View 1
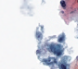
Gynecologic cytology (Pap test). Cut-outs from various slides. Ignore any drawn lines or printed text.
This shows Trichomonas vaginalis.
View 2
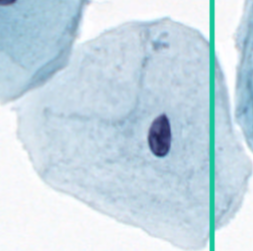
The finding here is intermediate squamous cell(s).
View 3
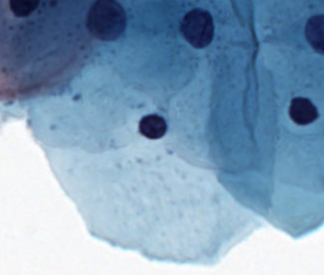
Superficial squamous cell(s).